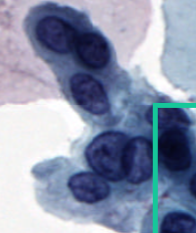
Pap test, light microscopy.
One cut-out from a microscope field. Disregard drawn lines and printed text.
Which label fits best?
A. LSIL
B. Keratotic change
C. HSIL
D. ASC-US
C. HSIL